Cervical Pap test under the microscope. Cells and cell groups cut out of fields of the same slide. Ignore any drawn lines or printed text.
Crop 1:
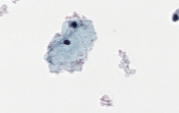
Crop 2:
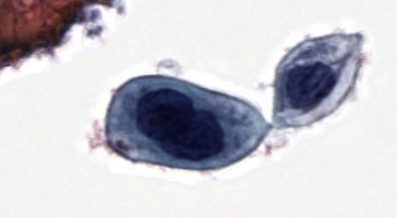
Crop 1: superficial squamous cell(s)
Crop 2: ASC-H